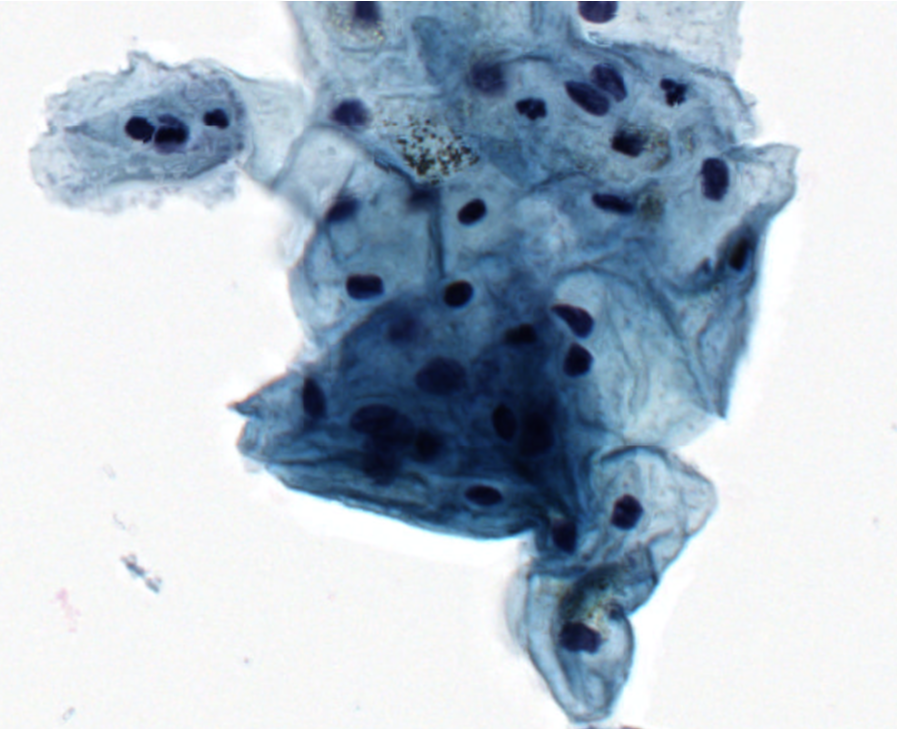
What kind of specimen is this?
Gynecologic cytology (Pap test).
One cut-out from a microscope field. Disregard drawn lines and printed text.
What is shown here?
Intermediate squamous cell(s). Category: normal cellular component.